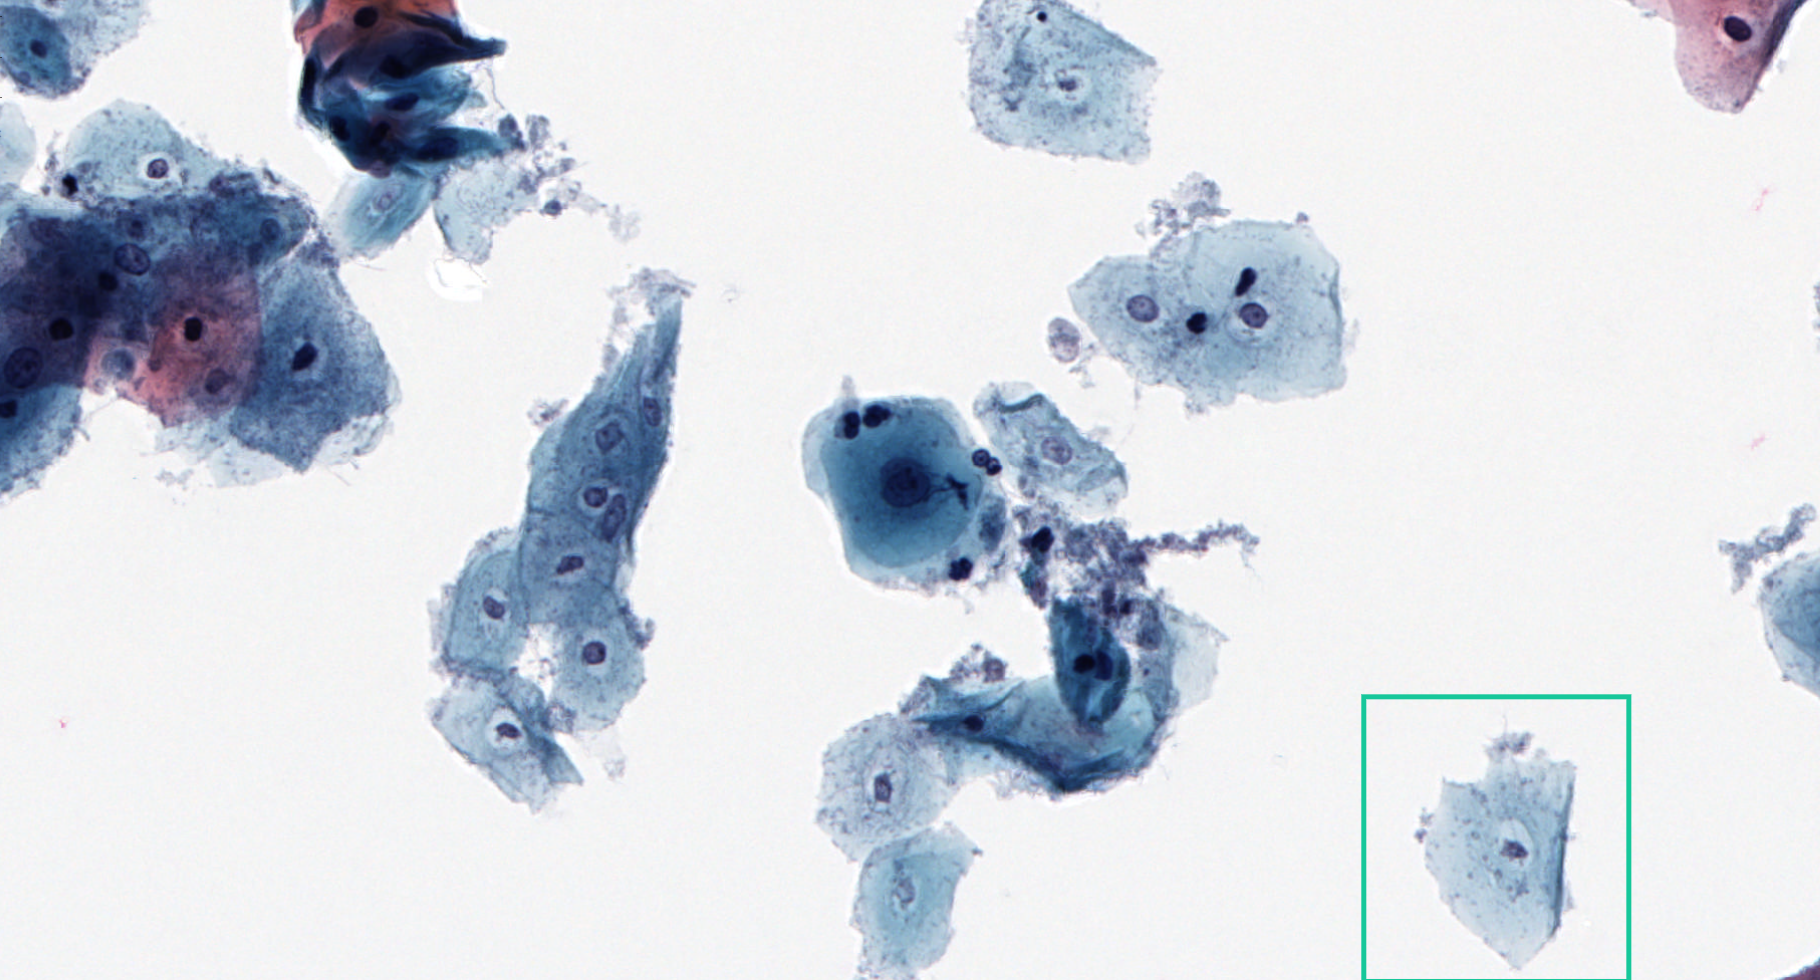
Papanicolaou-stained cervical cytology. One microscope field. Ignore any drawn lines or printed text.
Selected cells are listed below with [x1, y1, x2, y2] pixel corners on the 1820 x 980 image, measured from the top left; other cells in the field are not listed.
- [366, 629, 655, 848]: squamous cell(s) with a perinuclear halo
- [918, 0, 1235, 198]: squamous cell(s) with a perinuclear halo
- [1364, 697, 1629, 980]: squamous cell(s) with a perinuclear halo